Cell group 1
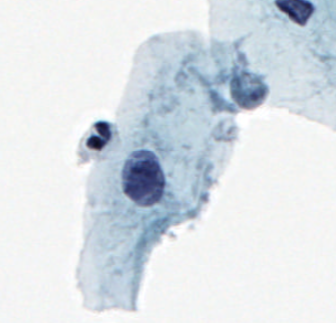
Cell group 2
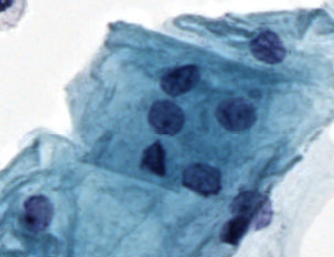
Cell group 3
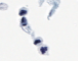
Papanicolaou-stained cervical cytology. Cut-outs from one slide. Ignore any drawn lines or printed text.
Cell group 1: intermediate squamous cell(s)
Cell group 2: intermediate squamous cell(s)
Cell group 3: neutrophil(s)